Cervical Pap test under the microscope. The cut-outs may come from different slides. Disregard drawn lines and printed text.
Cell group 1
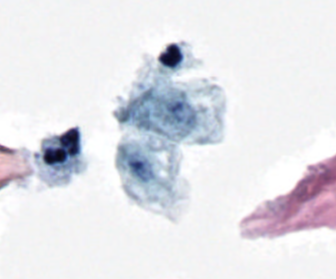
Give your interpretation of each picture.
This shows neutrophil(s).
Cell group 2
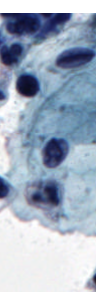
Intermediate squamous cell(s).
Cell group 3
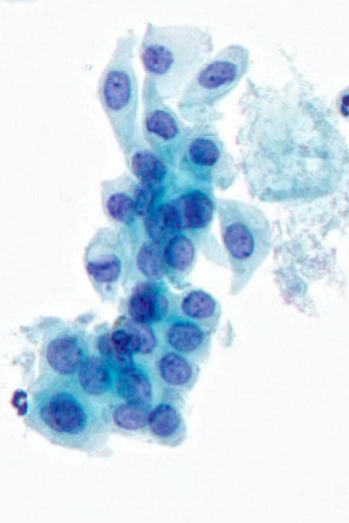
Squamous metaplasia. Category: non-neoplastic finding.